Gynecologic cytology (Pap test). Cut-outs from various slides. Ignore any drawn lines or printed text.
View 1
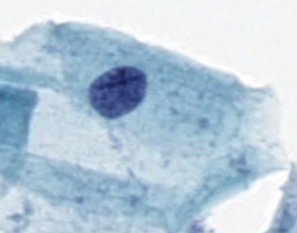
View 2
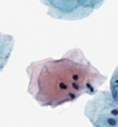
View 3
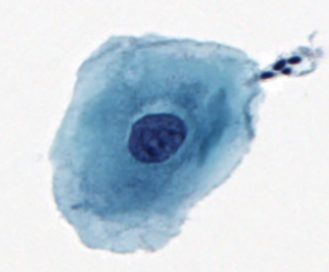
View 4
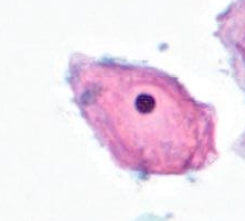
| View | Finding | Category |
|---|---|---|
| 1 | intermediate squamous cell(s) | normal cellular component |
| 2 | superficial squamous cell(s) | normal cellular component |
| 3 | intermediate squamous cell(s) | normal cellular component |
| 4 | superficial squamous cell(s) | normal cellular component |